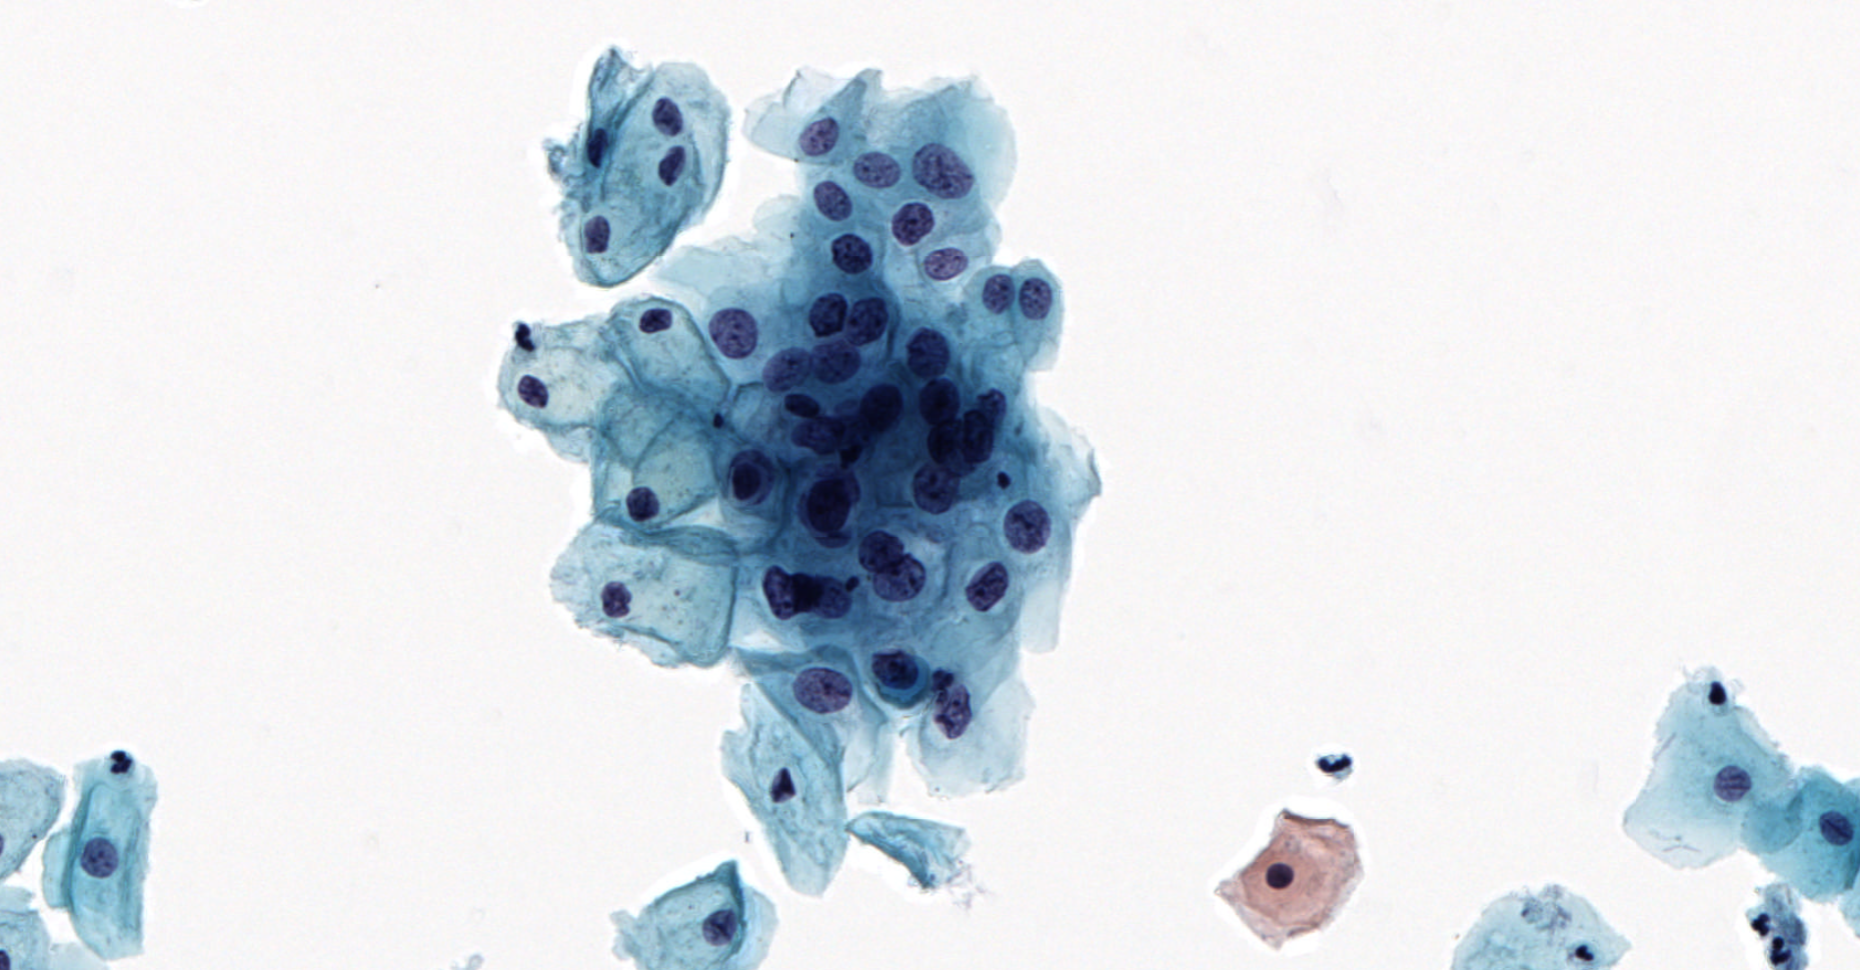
Gynecologic cytology (Pap test).
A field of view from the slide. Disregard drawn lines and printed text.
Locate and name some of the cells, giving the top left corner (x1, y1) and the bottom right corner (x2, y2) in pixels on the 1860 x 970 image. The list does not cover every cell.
- x1=0, y1=716, x2=245, y2=970: intermediate squamous cell(s)
- x1=656, y1=55, x2=1269, y2=790: LSIL
- x1=1193, y1=779, x2=1449, y2=949: intermediate squamous cell(s)
- x1=1558, y1=643, x2=1860, y2=908: intermediate squamous cell(s)